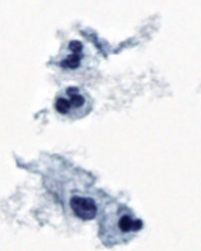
Cervical cytology, Papanicolaou stain.
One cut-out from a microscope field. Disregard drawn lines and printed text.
Finding: polymorphonuclear neutrophil(s)